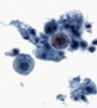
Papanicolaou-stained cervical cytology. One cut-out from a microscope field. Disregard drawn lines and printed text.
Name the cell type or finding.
This shows squamous metaplasia.